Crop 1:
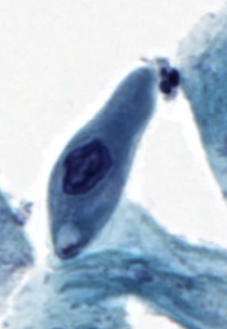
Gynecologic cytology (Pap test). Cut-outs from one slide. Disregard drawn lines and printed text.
Read as atypical squamous cells of undetermined significance (ASC-US).
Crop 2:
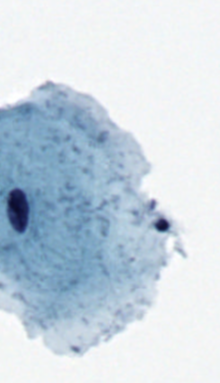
Interpretation: intermediate squamous cell(s).
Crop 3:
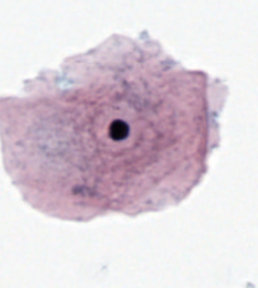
Superficial squamous cell(s).
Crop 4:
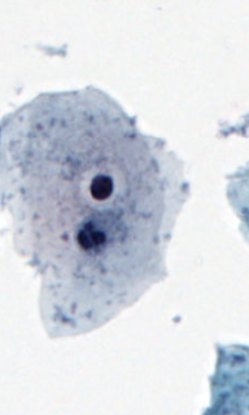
Shift in flora suggestive of bacterial vaginosis.
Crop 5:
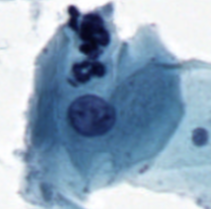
Atypical squamous cells of undetermined significance (ASC-US).